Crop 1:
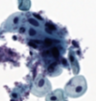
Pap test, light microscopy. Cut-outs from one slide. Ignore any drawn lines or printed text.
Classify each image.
Interpretation: atypical squamous cells, cannot exclude HSIL (ASC-H).
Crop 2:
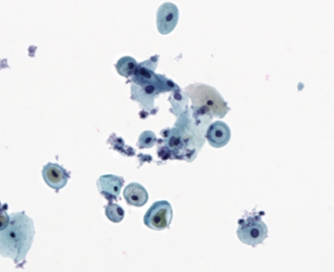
Parabasal cell(s).
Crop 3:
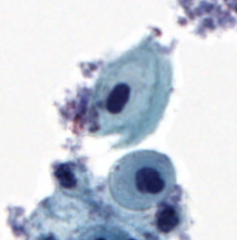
The finding here is parabasal cell(s).
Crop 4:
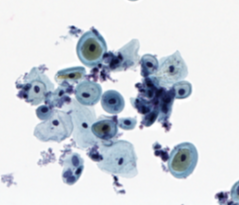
Interpretation: parabasal cell(s).
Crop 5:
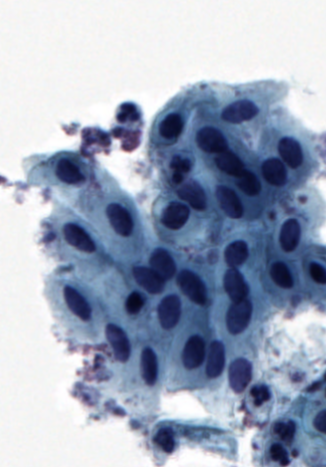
The finding here is atypical squamous cells, cannot exclude HSIL (ASC-H).
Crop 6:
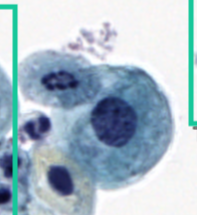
Atypical squamous cells, cannot exclude HSIL (ASC-H).